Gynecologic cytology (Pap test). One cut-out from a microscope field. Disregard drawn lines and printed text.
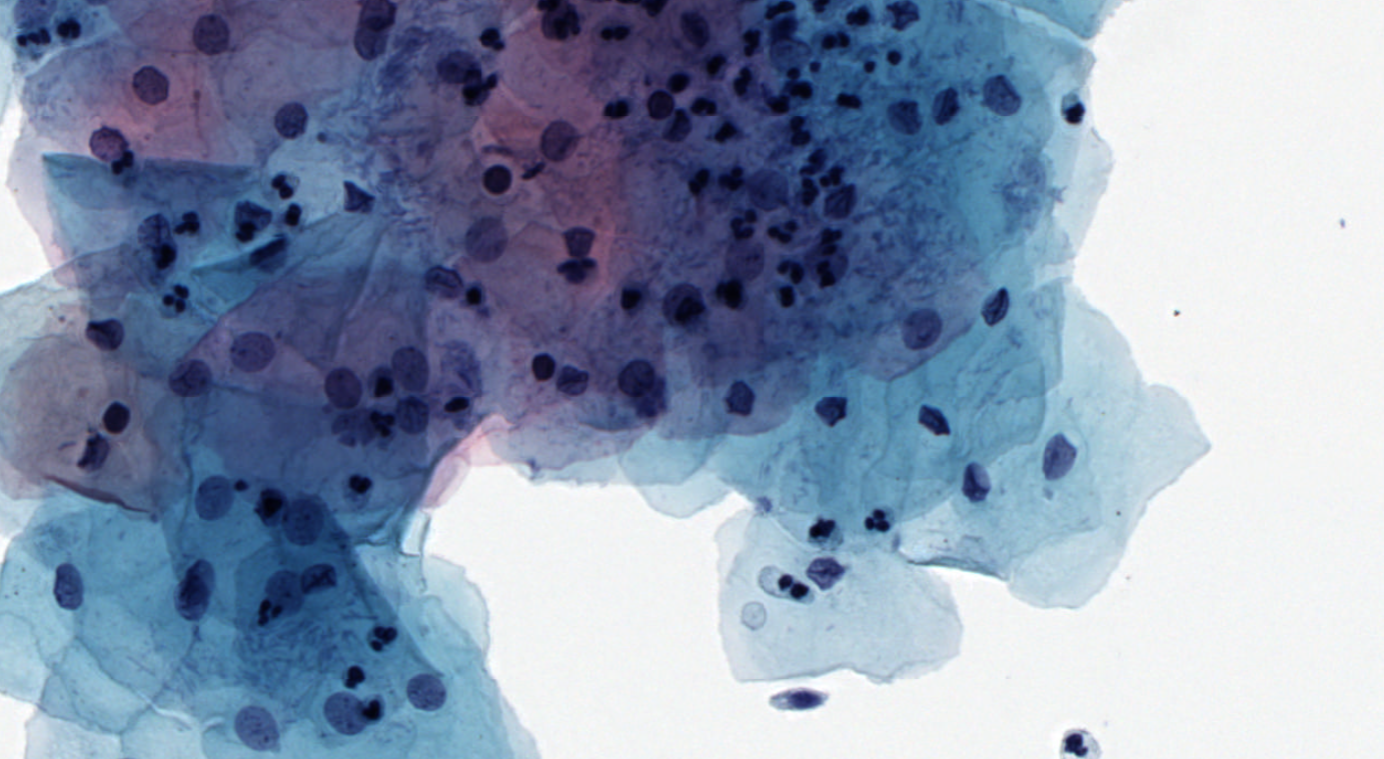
Finding: intermediate squamous cell(s)
Category: normal cellular component